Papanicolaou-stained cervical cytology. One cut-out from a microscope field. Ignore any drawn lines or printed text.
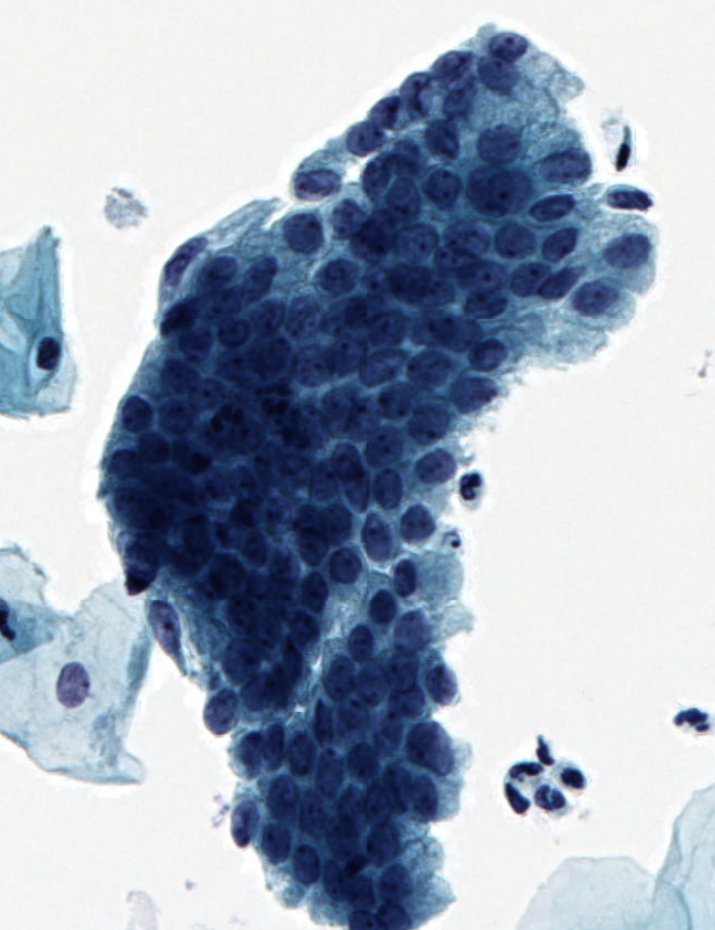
Finding: endocervical glandular cell(s)
Category: normal cellular component